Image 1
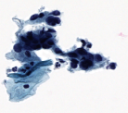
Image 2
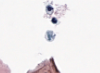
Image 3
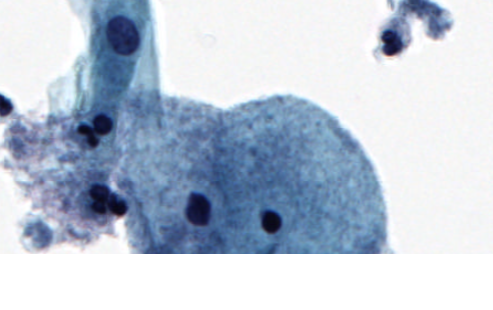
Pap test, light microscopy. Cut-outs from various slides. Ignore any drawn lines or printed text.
Image 1: high-grade squamous intraepithelial lesion (HSIL)
Image 2: Trichomonas vaginalis
Image 3: Gardnerella vaginalis